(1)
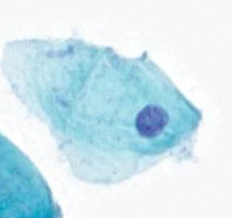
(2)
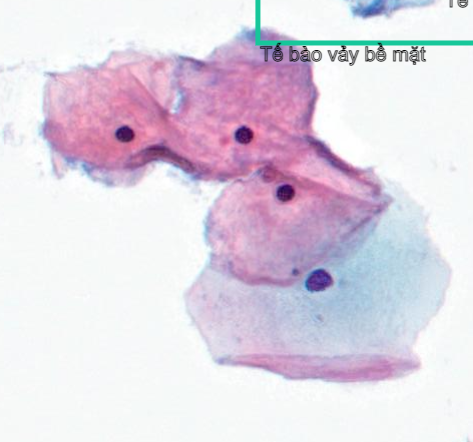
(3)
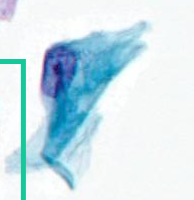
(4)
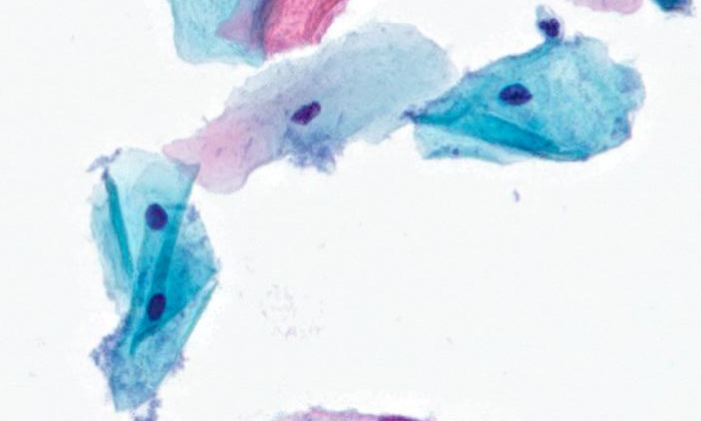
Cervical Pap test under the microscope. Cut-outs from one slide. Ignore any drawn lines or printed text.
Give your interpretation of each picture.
Image 1: intermediate squamous cell(s)
Image 2: superficial squamous cell(s)
Image 3: atypical squamous cells of undetermined significance (ASC-US)
Image 4: superficial squamous cell(s)